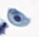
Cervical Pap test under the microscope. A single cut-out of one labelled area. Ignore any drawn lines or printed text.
The finding here is squamous metaplasia.